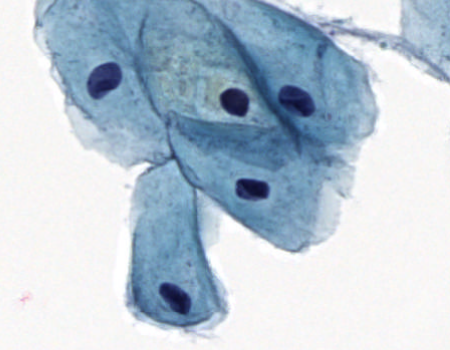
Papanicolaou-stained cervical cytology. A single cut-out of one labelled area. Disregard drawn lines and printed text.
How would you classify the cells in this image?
Seen here: intermediate squamous cell(s) (category: normal cellular component).